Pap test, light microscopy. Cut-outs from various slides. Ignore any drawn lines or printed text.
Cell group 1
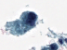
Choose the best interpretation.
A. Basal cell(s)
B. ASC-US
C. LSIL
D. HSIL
C. LSIL
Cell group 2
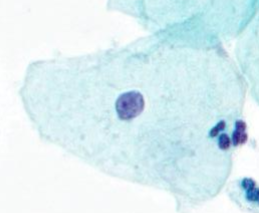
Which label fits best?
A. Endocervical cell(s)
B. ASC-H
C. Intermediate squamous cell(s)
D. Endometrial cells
C. Intermediate squamous cell(s)
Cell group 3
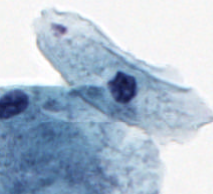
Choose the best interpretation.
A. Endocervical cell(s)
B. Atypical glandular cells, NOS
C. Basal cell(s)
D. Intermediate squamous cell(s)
D. Intermediate squamous cell(s)